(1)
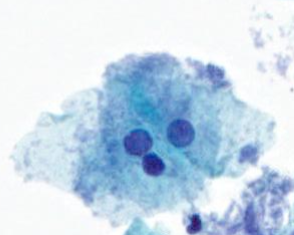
Pap test, light microscopy.
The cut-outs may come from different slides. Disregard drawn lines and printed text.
The finding here is Gardnerella vaginalis (shift in flora suggestive of bacterial vaginosis).
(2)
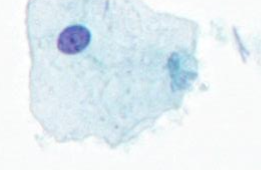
The finding here is intermediate squamous cell(s).